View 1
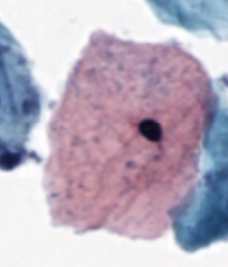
Gynecologic cytology (Pap test).
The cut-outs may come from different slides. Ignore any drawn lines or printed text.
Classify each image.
Seen here: superficial squamous cell(s) (category: normal cellular component).
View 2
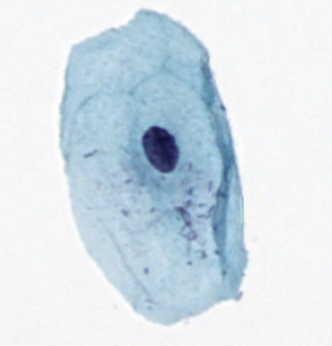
This shows intermediate squamous cell(s).
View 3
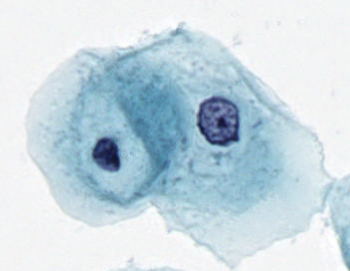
Intermediate squamous cell(s). Category: normal cellular component.
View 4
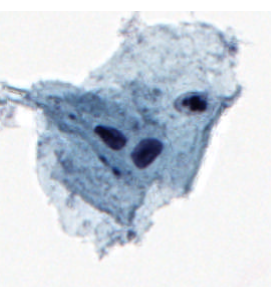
Superficial squamous cell(s).
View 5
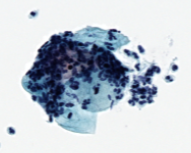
This shows neutrophil(s).
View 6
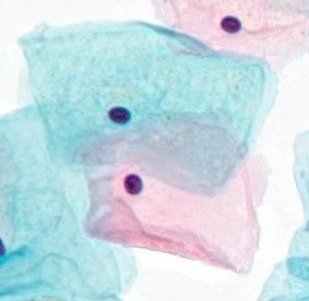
The finding here is superficial squamous cell(s).